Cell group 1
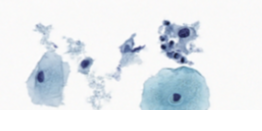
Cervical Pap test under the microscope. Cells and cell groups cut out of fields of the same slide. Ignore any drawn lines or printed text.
The finding here is superficial squamous cell(s).
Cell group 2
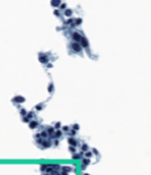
Endocervical cell(s). Category: normal cellular component.
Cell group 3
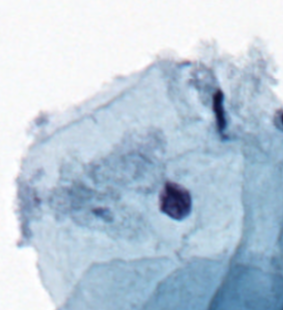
Read as intermediate squamous cell(s).
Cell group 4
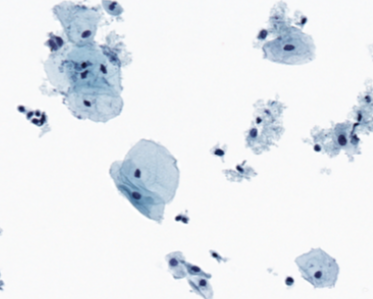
Superficial squamous cell(s).